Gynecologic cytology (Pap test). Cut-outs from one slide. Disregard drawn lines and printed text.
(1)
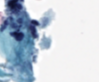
Trichomonas vaginalis. Category: organism.
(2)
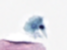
Read as Trichomonas vaginalis.
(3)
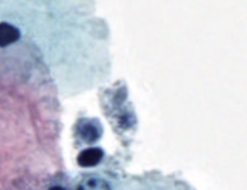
Seen here: Trichomonas vaginalis (category: organism).
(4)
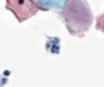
Trichomonas vaginalis.
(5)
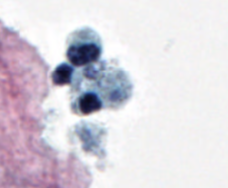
This shows Trichomonas vaginalis.